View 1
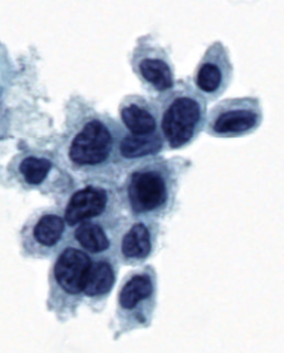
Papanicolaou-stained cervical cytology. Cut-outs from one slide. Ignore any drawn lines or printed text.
Seen here: HSIL (category: epithelial cell abnormality, squamous).
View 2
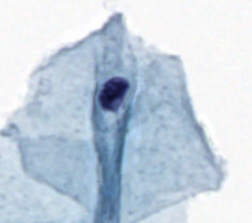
The finding here is intermediate squamous cell(s).
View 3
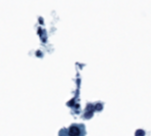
Polymorphonuclear neutrophil(s).
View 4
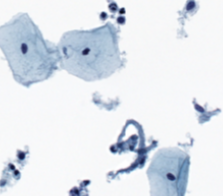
This shows superficial squamous cell(s).